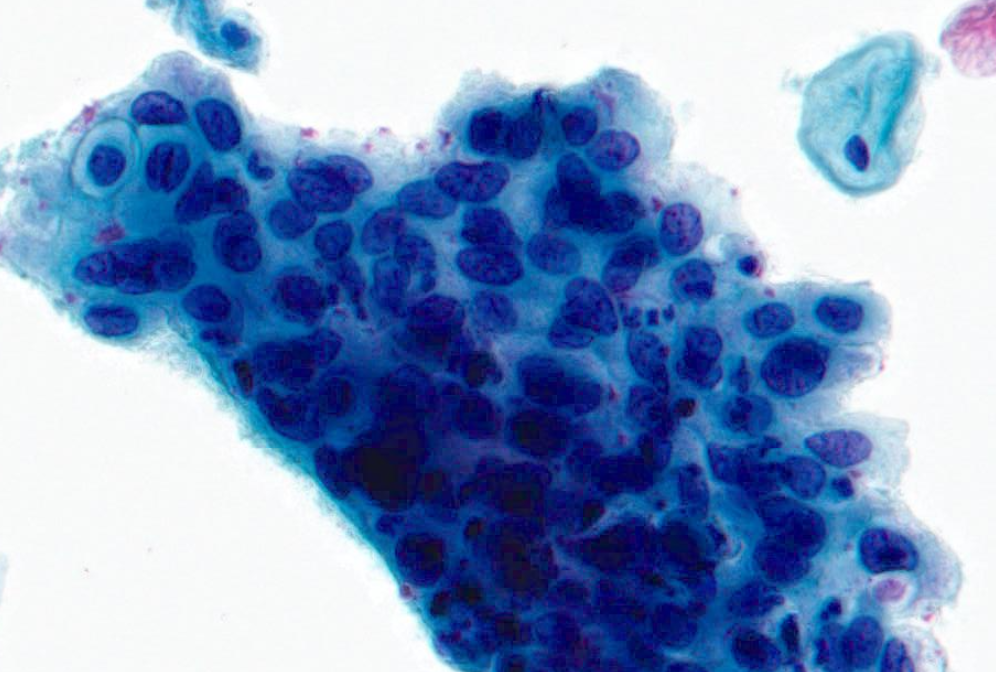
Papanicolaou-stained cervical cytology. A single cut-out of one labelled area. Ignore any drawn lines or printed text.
{"finding": "squamous metaplasia", "category": "non-neoplastic finding"}